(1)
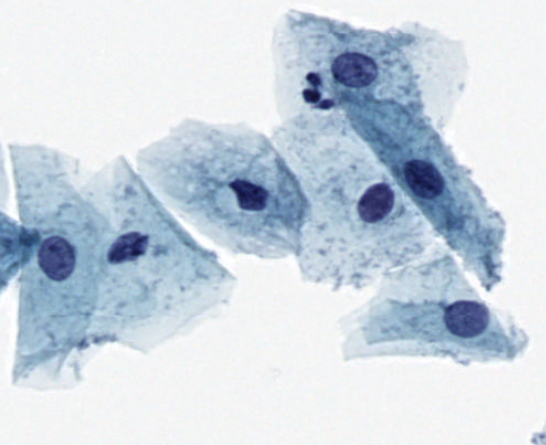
Gynecologic cytology (Pap test).
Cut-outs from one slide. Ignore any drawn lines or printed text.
Seen here: intermediate squamous cell(s) (category: normal cellular component).
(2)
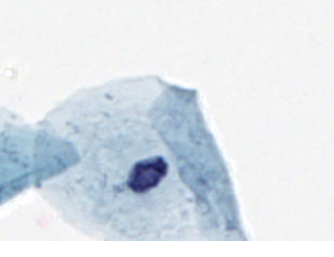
Read as superficial squamous cell(s).